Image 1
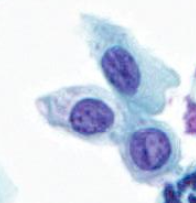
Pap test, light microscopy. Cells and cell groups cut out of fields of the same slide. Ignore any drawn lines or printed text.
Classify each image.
This shows ASC-H.
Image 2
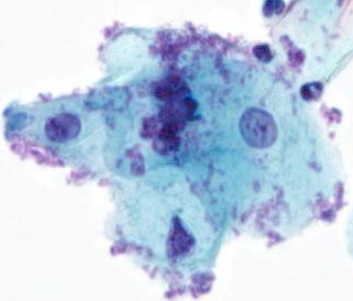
Read as shift in flora suggestive of bacterial vaginosis.
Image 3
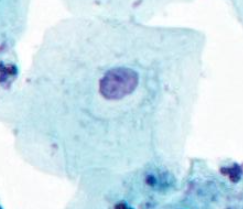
Superficial squamous cell(s).
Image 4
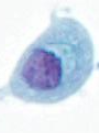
Squamous metaplasia.
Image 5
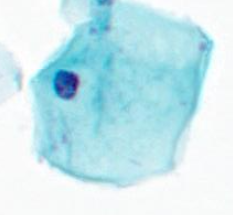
The finding here is superficial squamous cell(s).